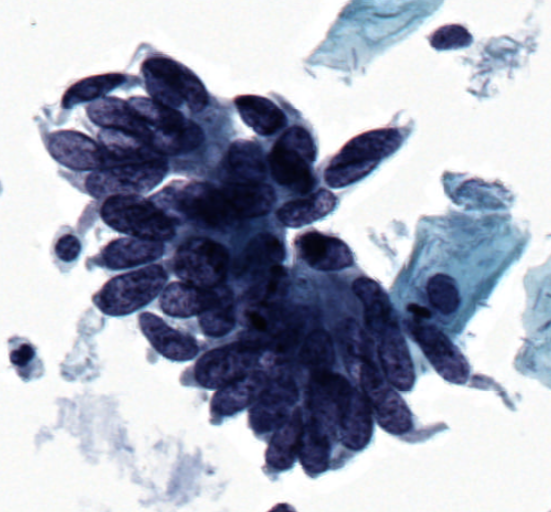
Cervical cytology, Papanicolaou stain.
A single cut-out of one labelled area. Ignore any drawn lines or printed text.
Finding: adenocarcinoma in situ (AIS)
Category: epithelial cell abnormality, glandular